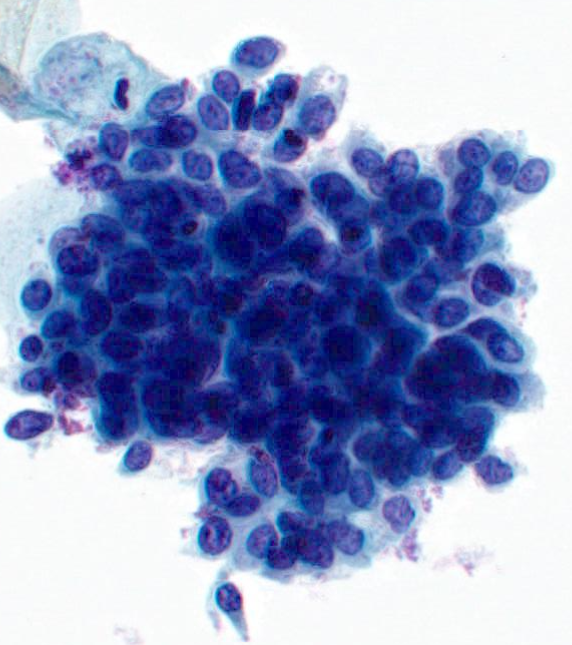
Gynecologic cytology (Pap test).
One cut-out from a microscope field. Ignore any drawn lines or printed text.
Finding: high-grade squamous intraepithelial lesion (HSIL)
Category: epithelial cell abnormality, squamous